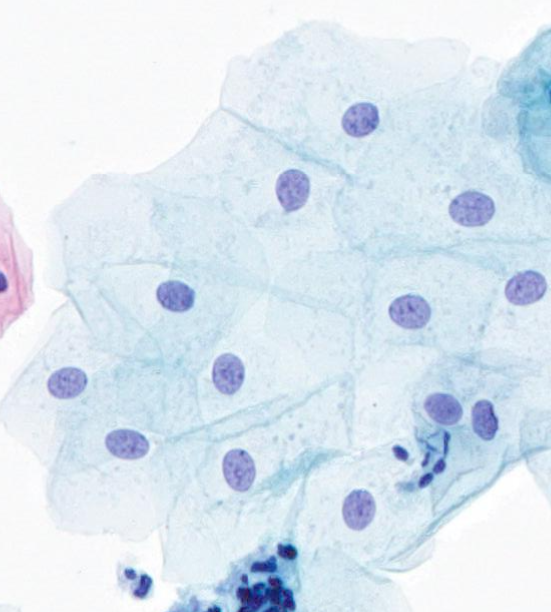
Cervical cytology, Papanicolaou stain.
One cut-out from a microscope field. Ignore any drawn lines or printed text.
The finding here is intermediate squamous cell(s).